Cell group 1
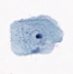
Pap test, light microscopy.
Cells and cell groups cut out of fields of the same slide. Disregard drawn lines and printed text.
{"finding": "superficial squamous cell(s)", "category": "normal cellular component"}
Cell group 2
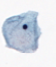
{"finding": "superficial squamous cell(s)", "category": "normal cellular component"}
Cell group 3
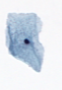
{"finding": "superficial squamous cell(s)", "category": "normal cellular component"}
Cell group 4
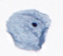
{"finding": "superficial squamous cell(s)", "category": "normal cellular component"}
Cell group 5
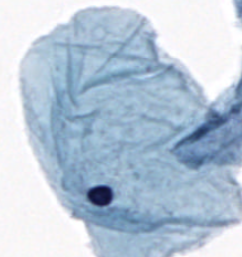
{"finding": "superficial squamous cell(s)", "category": "normal cellular component"}
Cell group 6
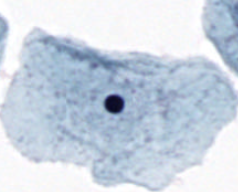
{"finding": "superficial squamous cell(s)", "category": "normal cellular component"}